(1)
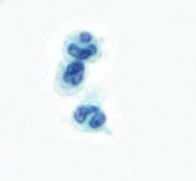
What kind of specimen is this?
Gynecologic cytology (Pap test).
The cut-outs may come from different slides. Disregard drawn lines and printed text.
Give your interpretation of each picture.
Interpretation: polymorphonuclear neutrophil(s).
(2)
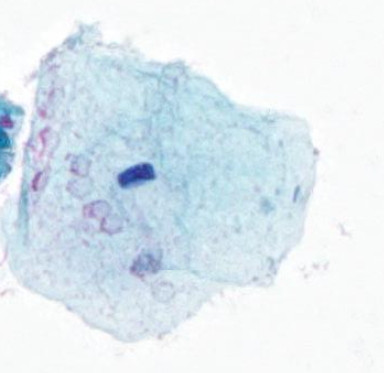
Read as superficial squamous cell(s).
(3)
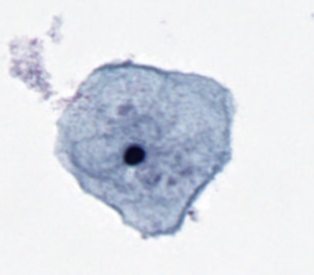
This shows superficial squamous cell(s).
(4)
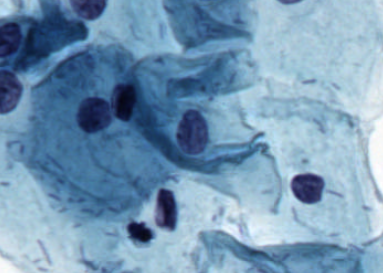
This shows intermediate squamous cell(s).
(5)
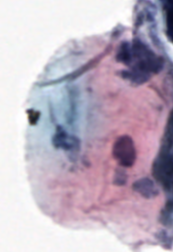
Read as superficial squamous cell(s).